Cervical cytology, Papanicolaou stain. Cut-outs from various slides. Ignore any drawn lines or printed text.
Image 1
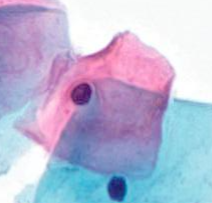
{"finding": "superficial squamous cell(s)", "category": "normal cellular component"}
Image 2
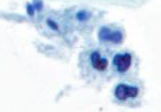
{"finding": "neutrophil(s)"}